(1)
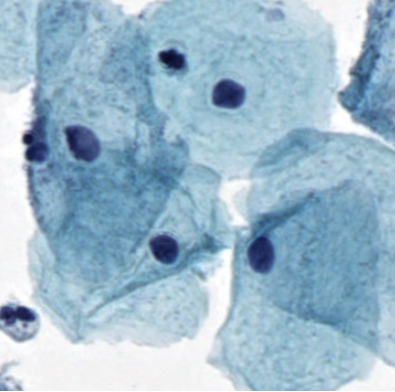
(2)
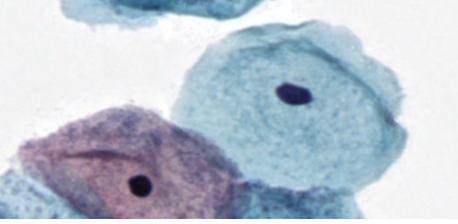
Papanicolaou-stained cervical cytology.
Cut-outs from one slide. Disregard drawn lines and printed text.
Image 1: intermediate squamous cell(s)
Image 2: superficial squamous cell(s)